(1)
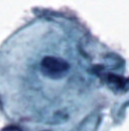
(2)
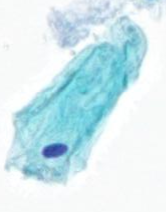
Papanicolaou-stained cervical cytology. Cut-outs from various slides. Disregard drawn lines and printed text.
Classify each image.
Image 1: intermediate squamous cell(s)
Image 2: intermediate squamous cell(s)